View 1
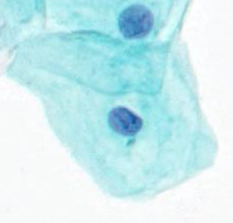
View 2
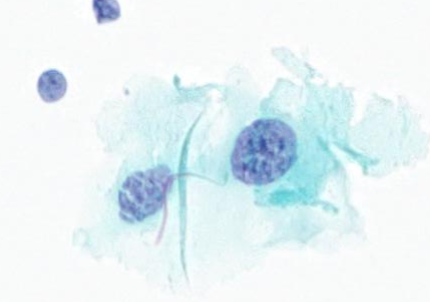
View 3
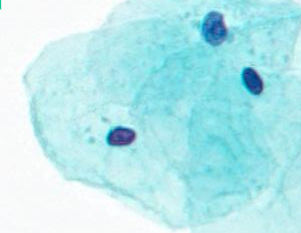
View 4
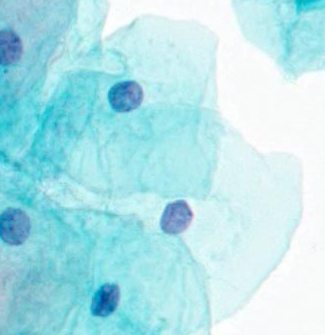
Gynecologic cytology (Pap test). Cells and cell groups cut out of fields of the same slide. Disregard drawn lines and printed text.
{"view_1": "intermediate squamous cell(s)", "view_2": "ASC-US", "view_3": "superficial squamous cell(s)", "view_4": "intermediate squamous cell(s)"}